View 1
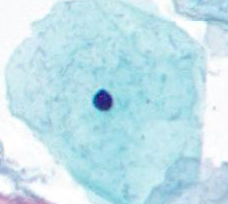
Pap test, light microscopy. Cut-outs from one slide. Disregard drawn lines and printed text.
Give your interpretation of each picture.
Seen here: superficial squamous cell(s) (category: normal cellular component).
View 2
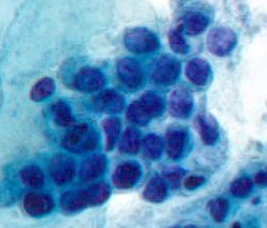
Read as atypical endocervical cells, favor neoplastic.
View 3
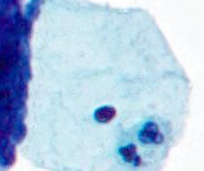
Interpretation: superficial squamous cell(s).